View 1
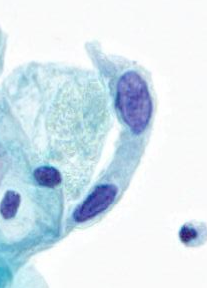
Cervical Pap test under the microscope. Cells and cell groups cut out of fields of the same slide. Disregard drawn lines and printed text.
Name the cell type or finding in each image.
The finding here is low-grade squamous intraepithelial lesion (LSIL).
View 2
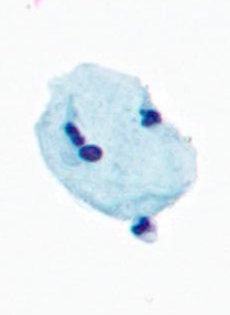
Seen here: superficial squamous cell(s) (category: normal cellular component).
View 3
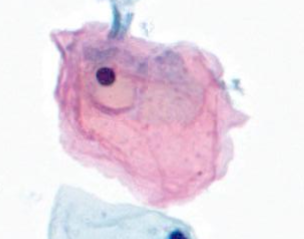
Seen here: superficial squamous cell(s) (category: normal cellular component).
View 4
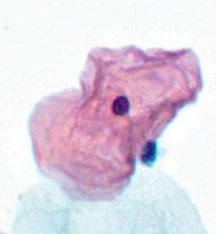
This shows superficial squamous cell(s).
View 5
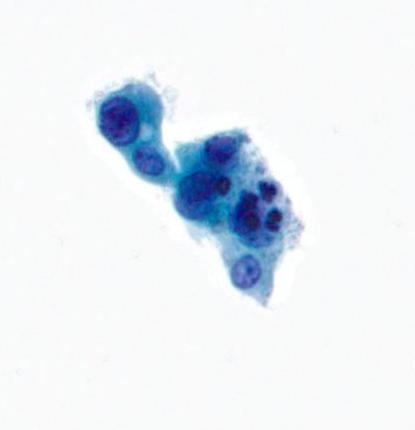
Read as HSIL.